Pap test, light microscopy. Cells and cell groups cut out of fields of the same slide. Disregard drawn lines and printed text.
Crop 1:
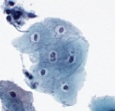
This shows squamous cell(s) with a perinuclear halo.
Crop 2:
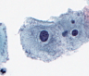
Seen here: atypical squamous cells of undetermined significance (ASC-US) (category: epithelial cell abnormality, squamous).
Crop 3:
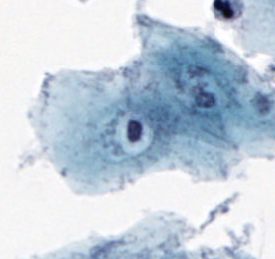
The finding here is squamous cell(s) with a perinuclear halo.
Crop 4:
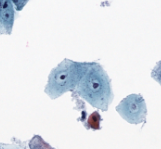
Read as squamous cell(s) with a perinuclear halo.